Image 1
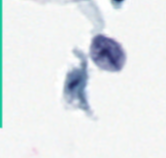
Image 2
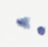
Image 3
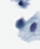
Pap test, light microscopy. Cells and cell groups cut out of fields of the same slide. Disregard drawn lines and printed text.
Image 1: Trichomonas vaginalis
Image 2: Trichomonas vaginalis
Image 3: Trichomonas vaginalis